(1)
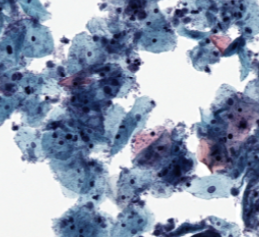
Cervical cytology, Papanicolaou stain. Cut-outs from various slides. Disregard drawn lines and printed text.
{"finding": "Gardnerella vaginalis", "category": "organism"}
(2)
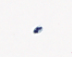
{"finding": "neutrophil(s)"}
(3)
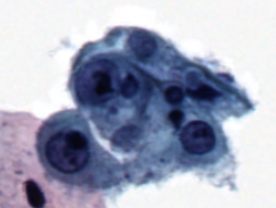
{"finding": "LSIL", "category": "epithelial cell abnormality, squamous"}
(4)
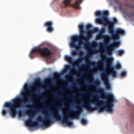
{"finding": "endocervical cell(s)", "category": "normal cellular component"}
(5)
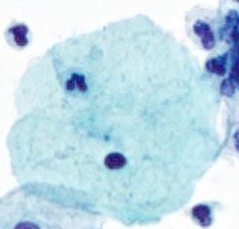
{"finding": "intermediate squamous cell(s)", "category": "normal cellular component"}